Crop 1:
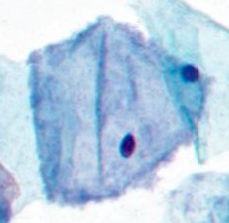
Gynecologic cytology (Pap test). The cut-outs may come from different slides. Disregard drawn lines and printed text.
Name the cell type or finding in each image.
Gardnerella vaginalis (shift in flora suggestive of bacterial vaginosis). Category: organism.
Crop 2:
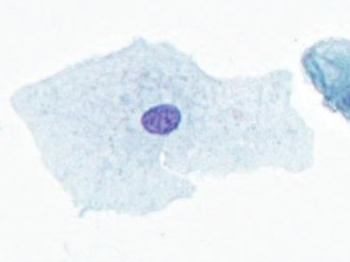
Read as intermediate squamous cell(s).
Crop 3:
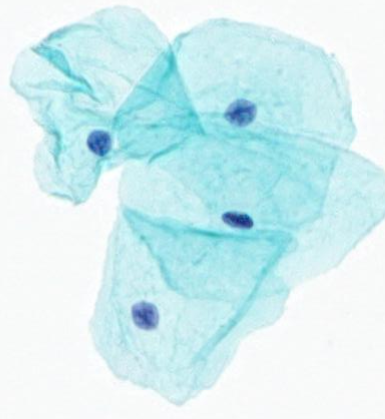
Seen here: intermediate squamous cell(s) (category: normal cellular component).